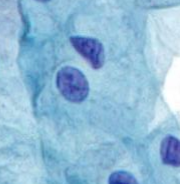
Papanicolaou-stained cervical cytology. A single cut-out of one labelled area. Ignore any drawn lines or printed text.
Seen here: intermediate squamous cell(s) (category: normal cellular component).